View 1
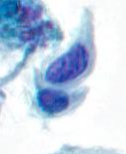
Cervical cytology, Papanicolaou stain.
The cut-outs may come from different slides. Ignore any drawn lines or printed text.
{"finding": "HSIL", "category": "epithelial cell abnormality, squamous"}
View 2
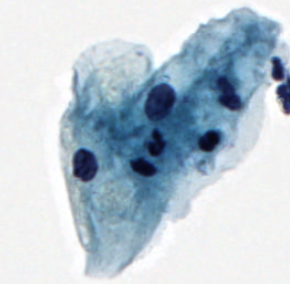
{"finding": "superficial squamous cell(s)", "category": "normal cellular component"}
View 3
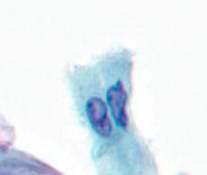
{"finding": "HSV-infected cell(s)", "category": "organism"}
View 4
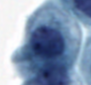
{"finding": "squamous metaplasia", "category": "non-neoplastic finding"}
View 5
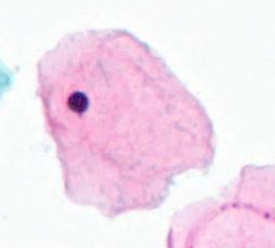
{"finding": "superficial squamous cell(s)", "category": "normal cellular component"}
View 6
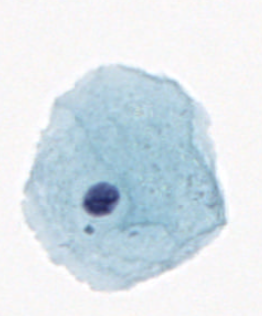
{"finding": "intermediate squamous cell(s)", "category": "normal cellular component"}